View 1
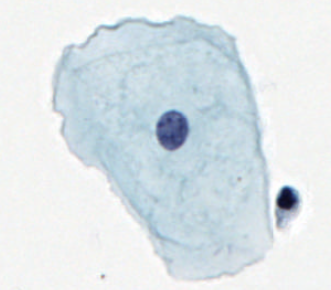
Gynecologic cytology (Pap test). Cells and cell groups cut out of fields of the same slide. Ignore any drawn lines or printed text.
Intermediate squamous cell(s).
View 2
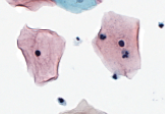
Superficial squamous cell(s).
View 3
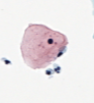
Superficial squamous cell(s). Category: normal cellular component.